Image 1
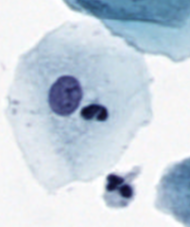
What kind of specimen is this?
Pap test, light microscopy.
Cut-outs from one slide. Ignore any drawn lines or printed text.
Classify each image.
The finding here is intermediate squamous cell(s).
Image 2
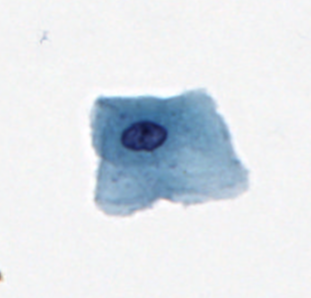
Intermediate squamous cell(s). Category: normal cellular component.
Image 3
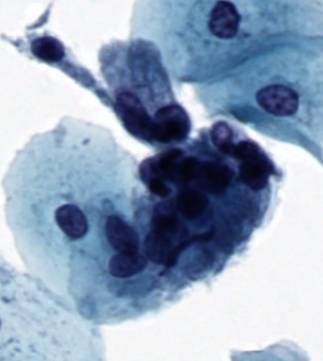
This shows endocervical glandular cell(s).
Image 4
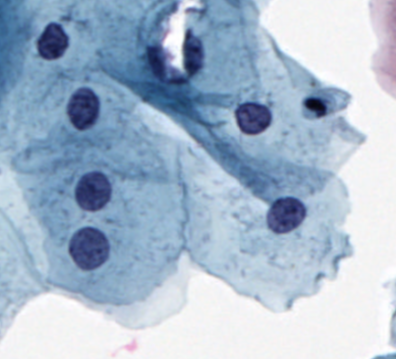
Read as intermediate squamous cell(s).
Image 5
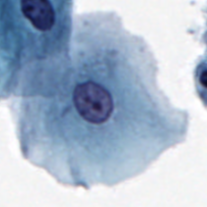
Intermediate squamous cell(s). Category: normal cellular component.